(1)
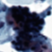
Papanicolaou-stained cervical cytology.
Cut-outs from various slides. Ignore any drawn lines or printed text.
Read as endocervical glandular cell(s).
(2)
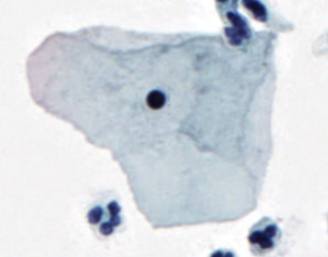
Read as superficial squamous cell(s).
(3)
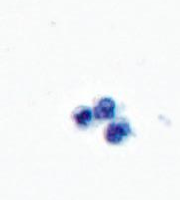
Interpretation: polymorphonuclear neutrophil(s).
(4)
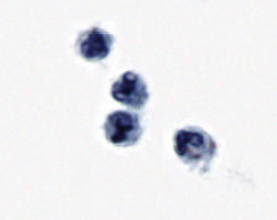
Interpretation: polymorphonuclear neutrophil(s).
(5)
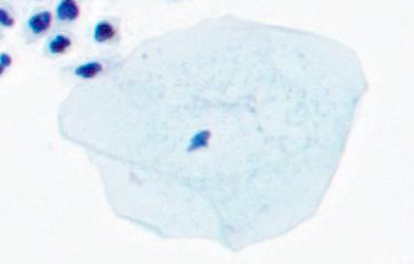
This shows superficial squamous cell(s).
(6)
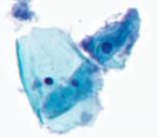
Superficial squamous cell(s). Category: normal cellular component.
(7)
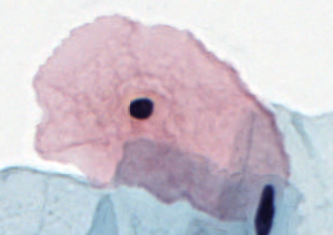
The finding here is superficial squamous cell(s).
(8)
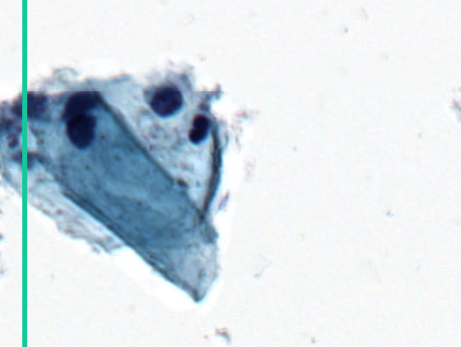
Intermediate squamous cell(s).